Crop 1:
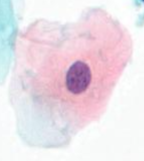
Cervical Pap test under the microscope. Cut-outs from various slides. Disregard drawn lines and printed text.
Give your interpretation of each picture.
This shows keratotic change.
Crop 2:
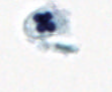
Polymorphonuclear neutrophil(s).
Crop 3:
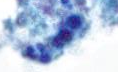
Polymorphonuclear neutrophil(s).
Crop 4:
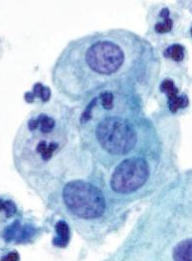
Interpretation: squamous metaplasia.